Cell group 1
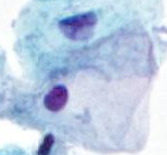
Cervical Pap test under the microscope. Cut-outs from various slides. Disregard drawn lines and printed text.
Finding: superficial squamous cell(s)
Category: normal cellular component
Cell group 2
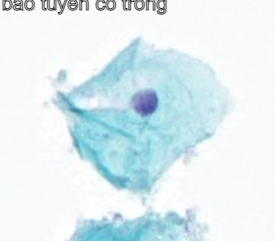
Finding: intermediate squamous cell(s)
Category: normal cellular component
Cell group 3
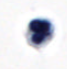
Finding: polymorphonuclear neutrophil(s)
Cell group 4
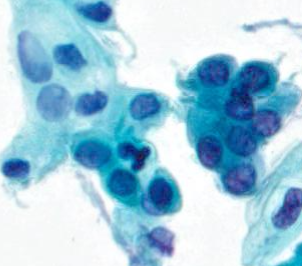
Finding: HSIL
Category: epithelial cell abnormality, squamous
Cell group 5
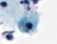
Finding: squamous metaplasia
Category: non-neoplastic finding